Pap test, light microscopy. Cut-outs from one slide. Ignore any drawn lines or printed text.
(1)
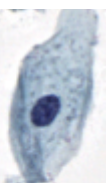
Squamous cell(s) with repair.
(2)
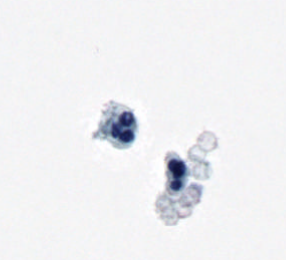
The finding here is polymorphonuclear neutrophil(s).
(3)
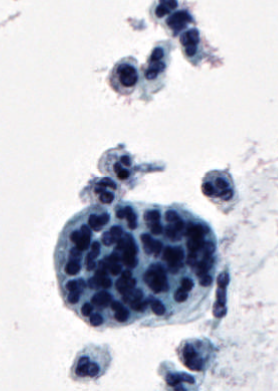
Read as polymorphonuclear neutrophil(s).
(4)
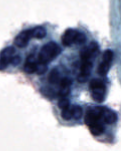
This shows polymorphonuclear neutrophil(s).